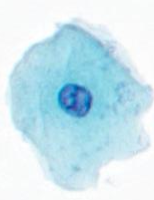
Cervical cytology, Papanicolaou stain.
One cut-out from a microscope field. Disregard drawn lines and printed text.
{"finding": "intermediate squamous cell(s)", "category": "normal cellular component"}